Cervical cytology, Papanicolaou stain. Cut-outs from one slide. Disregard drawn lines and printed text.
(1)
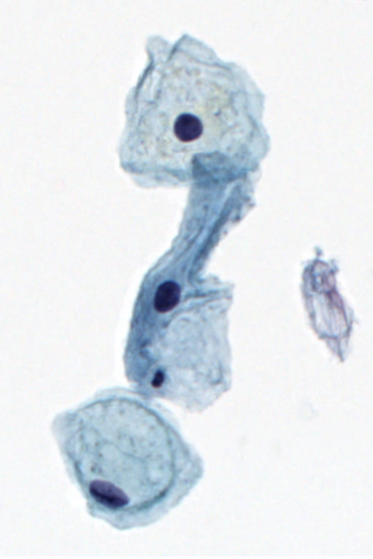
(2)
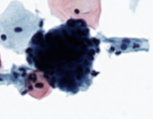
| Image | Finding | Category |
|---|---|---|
| 1 | intermediate squamous cell(s) | normal cellular component |
| 2 | endocervical glandular cell(s) | normal cellular component |